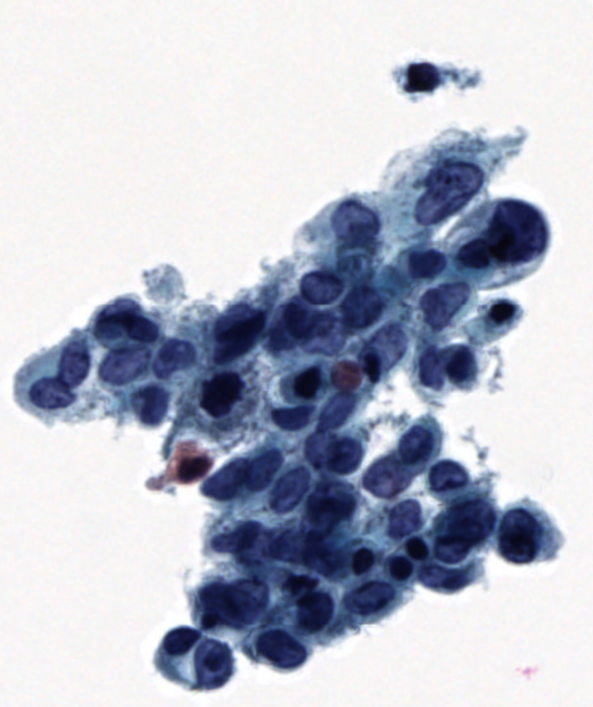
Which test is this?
Cervical cytology, Papanicolaou stain.
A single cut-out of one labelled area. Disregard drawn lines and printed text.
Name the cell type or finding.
The finding here is high-grade squamous intraepithelial lesion (HSIL).